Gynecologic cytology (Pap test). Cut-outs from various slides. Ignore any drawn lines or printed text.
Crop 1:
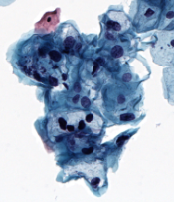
This shows LSIL.
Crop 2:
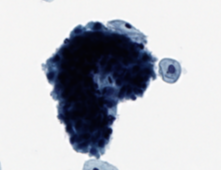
Parabasal cell(s). Category: normal cellular component.
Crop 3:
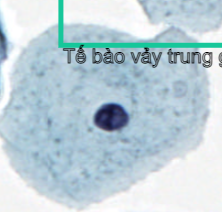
This shows intermediate squamous cell(s).
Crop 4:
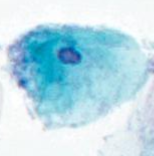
Intermediate squamous cell(s).
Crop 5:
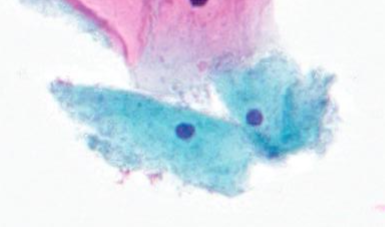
The finding here is superficial squamous cell(s).
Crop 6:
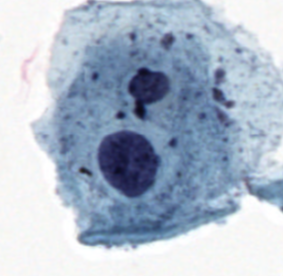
The finding here is atypical squamous cells of undetermined significance (ASC-US).
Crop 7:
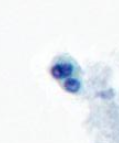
Read as neutrophil(s).
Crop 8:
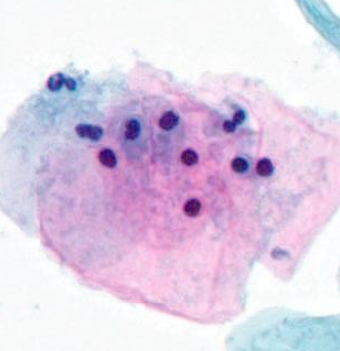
Superficial squamous cell(s). Category: normal cellular component.